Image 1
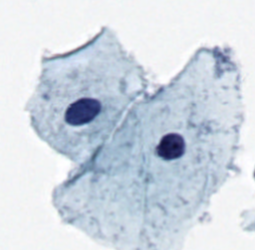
Cervical cytology, Papanicolaou stain.
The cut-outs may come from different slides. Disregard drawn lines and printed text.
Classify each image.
Superficial squamous cell(s). Category: normal cellular component.
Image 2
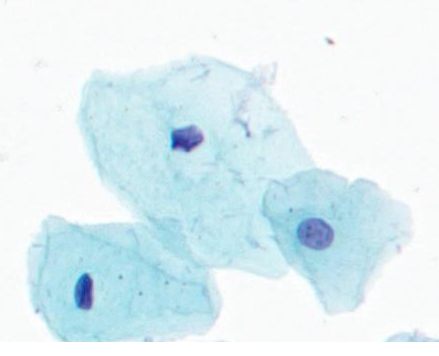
This shows intermediate squamous cell(s).